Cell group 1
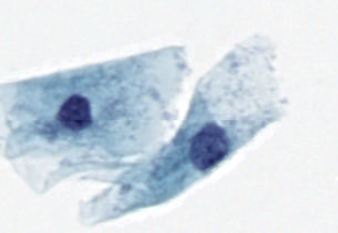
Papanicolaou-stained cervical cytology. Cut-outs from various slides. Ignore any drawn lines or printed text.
{"finding": "intermediate squamous cell(s)", "category": "normal cellular component"}
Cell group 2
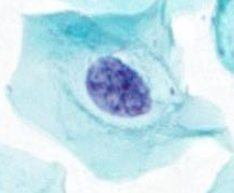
{"finding": "LSIL", "category": "epithelial cell abnormality, squamous"}
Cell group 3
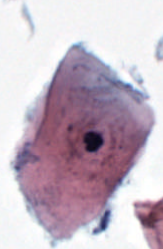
{"finding": "superficial squamous cell(s)", "category": "normal cellular component"}
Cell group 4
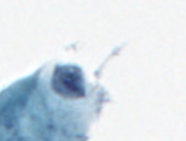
{"finding": "Trichomonas vaginalis", "category": "organism"}